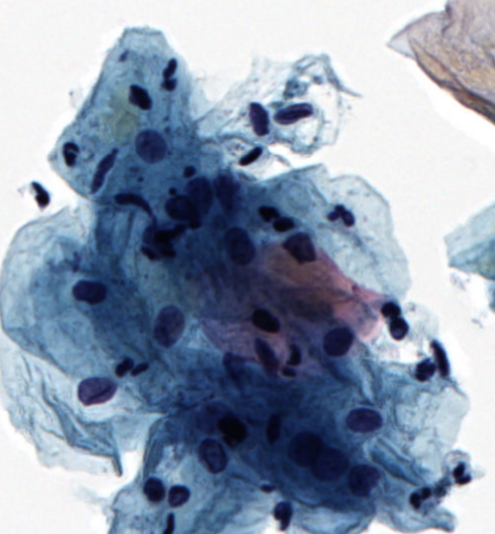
Cervical Pap test under the microscope.
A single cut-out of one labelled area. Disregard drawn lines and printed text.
ASC-US. Category: epithelial cell abnormality, squamous.